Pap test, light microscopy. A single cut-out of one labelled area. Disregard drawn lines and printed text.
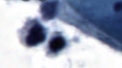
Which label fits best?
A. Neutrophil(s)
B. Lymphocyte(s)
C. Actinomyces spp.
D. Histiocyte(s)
A. Neutrophil(s)